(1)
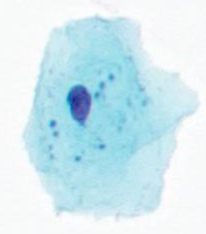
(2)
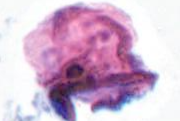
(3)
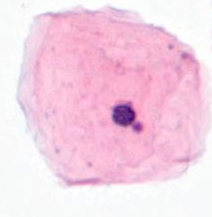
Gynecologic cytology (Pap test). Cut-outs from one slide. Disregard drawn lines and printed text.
Image 1: intermediate squamous cell(s)
Image 2: superficial squamous cell(s)
Image 3: superficial squamous cell(s)